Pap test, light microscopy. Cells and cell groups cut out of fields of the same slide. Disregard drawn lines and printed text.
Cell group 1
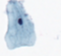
The finding here is intermediate squamous cell(s).
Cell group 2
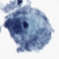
Shift in flora suggestive of bacterial vaginosis.
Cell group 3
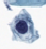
Atypical squamous cells, cannot exclude HSIL (ASC-H). Category: epithelial cell abnormality, squamous.
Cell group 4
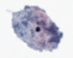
This shows shift in flora suggestive of bacterial vaginosis.
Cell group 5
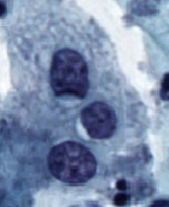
Atypical squamous cells, cannot exclude HSIL (ASC-H). Category: epithelial cell abnormality, squamous.
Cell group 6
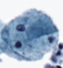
The finding here is shift in flora suggestive of bacterial vaginosis.